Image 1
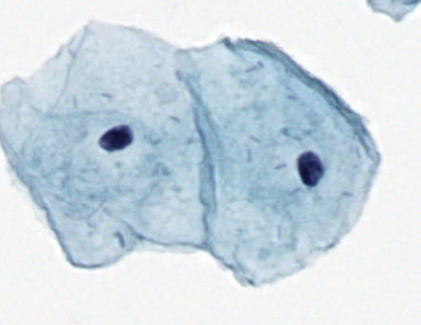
Cervical Pap test under the microscope.
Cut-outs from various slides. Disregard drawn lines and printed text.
{"finding": "intermediate squamous cell(s)", "category": "normal cellular component"}
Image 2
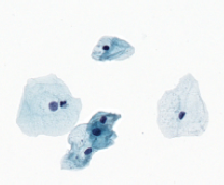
{"finding": "intermediate squamous cell(s)", "category": "normal cellular component"}
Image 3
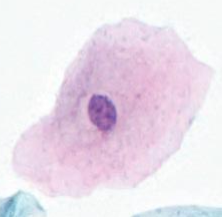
{"finding": "keratotic change", "category": "non-neoplastic finding"}
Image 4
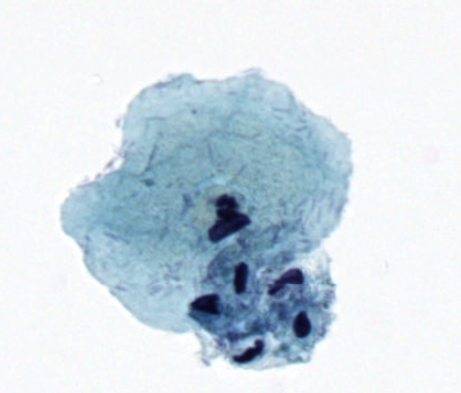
{"finding": "superficial squamous cell(s)", "category": "normal cellular component"}